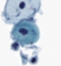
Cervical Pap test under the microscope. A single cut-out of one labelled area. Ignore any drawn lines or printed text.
Finding: squamous metaplasia
Category: non-neoplastic finding